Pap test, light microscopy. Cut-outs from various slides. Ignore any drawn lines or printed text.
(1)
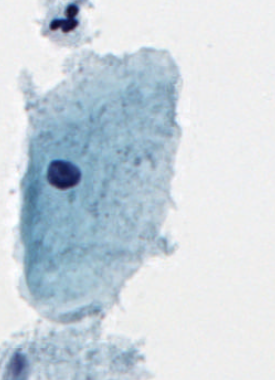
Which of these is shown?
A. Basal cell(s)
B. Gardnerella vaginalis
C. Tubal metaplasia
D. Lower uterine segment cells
B. Gardnerella vaginalis
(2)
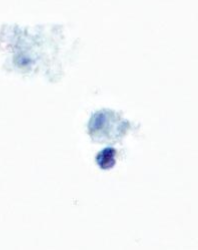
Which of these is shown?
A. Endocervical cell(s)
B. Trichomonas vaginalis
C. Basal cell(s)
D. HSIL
B. Trichomonas vaginalis